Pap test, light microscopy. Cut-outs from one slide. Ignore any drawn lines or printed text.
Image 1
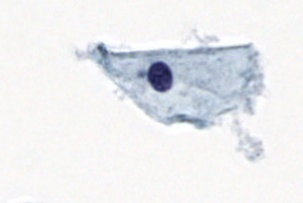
This shows intermediate squamous cell(s).
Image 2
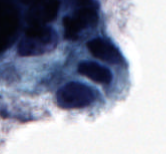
Read as HSIL.
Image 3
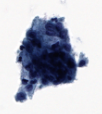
The finding here is HSIL.
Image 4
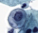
The finding here is parabasal cell(s).
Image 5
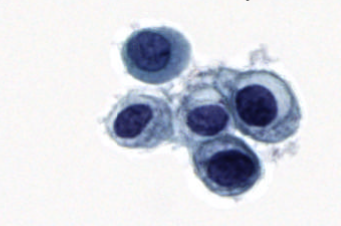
Read as HSIL.
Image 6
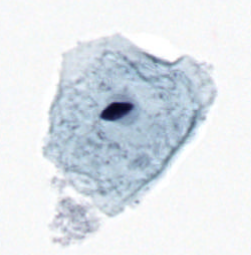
Interpretation: superficial squamous cell(s).
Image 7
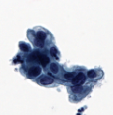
HSIL. Category: epithelial cell abnormality, squamous.
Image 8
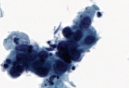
Read as HSIL.